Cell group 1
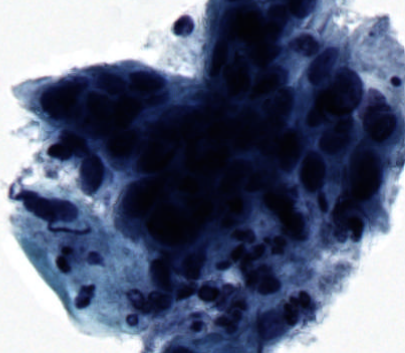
Gynecologic cytology (Pap test).
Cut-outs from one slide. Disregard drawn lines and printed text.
Finding: high-grade squamous intraepithelial lesion (HSIL)
Category: epithelial cell abnormality, squamous
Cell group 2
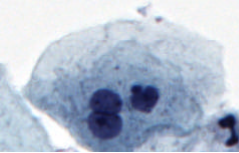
Finding: intermediate squamous cell(s)
Category: normal cellular component
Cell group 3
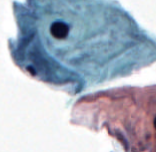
Finding: superficial squamous cell(s)
Category: normal cellular component
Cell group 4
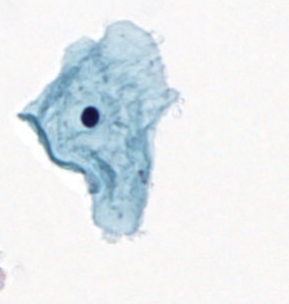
Finding: superficial squamous cell(s)
Category: normal cellular component
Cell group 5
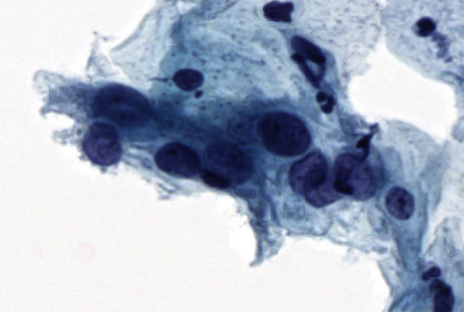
Finding: low-grade squamous intraepithelial lesion (LSIL)
Category: epithelial cell abnormality, squamous
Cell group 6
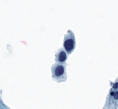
Finding: high-grade squamous intraepithelial lesion (HSIL)
Category: epithelial cell abnormality, squamous